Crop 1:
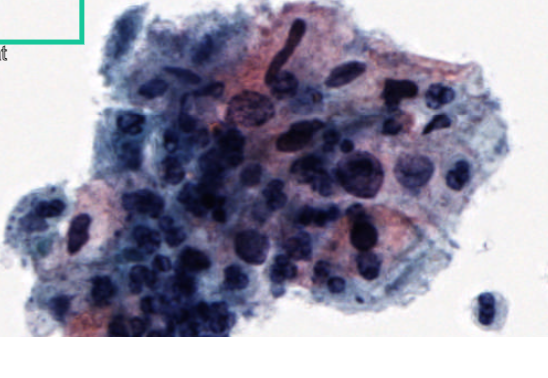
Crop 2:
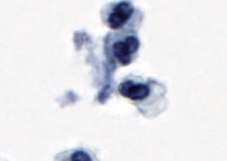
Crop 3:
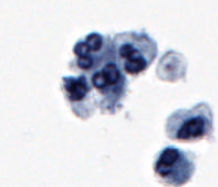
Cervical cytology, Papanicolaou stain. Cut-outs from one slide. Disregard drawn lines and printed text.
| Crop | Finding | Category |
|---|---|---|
| 1 | ASC-H | epithelial cell abnormality, squamous |
| 2 | neutrophil(s) | - |
| 3 | neutrophil(s) | - |